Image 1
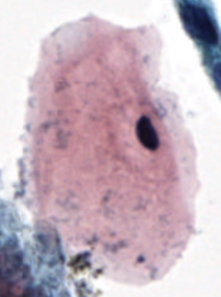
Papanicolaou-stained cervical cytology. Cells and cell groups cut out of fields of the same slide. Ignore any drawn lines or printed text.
Finding: superficial squamous cell(s)
Category: normal cellular component
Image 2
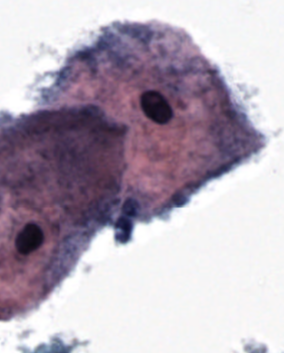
Finding: Gardnerella vaginalis (shift in flora suggestive of bacterial vaginosis)
Category: organism
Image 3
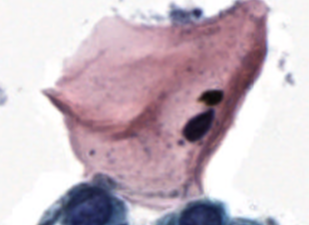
Finding: superficial squamous cell(s)
Category: normal cellular component
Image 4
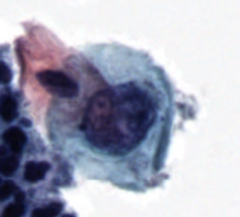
Finding: atypical squamous cells, cannot exclude HSIL (ASC-H)
Category: epithelial cell abnormality, squamous
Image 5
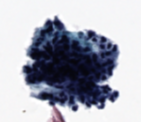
Finding: endocervical glandular cell(s)
Category: normal cellular component